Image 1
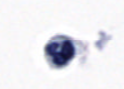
Gynecologic cytology (Pap test).
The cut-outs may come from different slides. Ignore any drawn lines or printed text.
Polymorphonuclear neutrophil(s).
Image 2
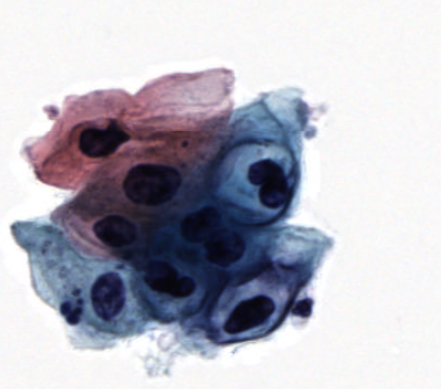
Interpretation: low-grade squamous intraepithelial lesion (LSIL).
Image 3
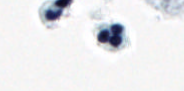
Read as polymorphonuclear neutrophil(s).
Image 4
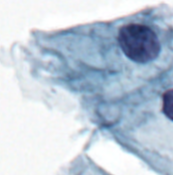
Intermediate squamous cell(s).
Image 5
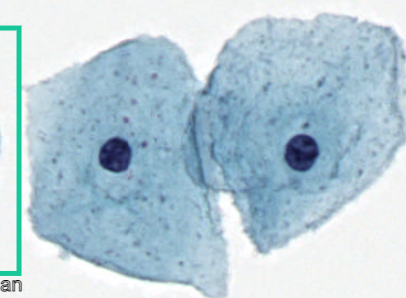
This shows intermediate squamous cell(s).
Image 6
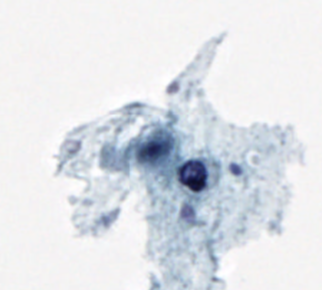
The finding here is Trichomonas vaginalis.